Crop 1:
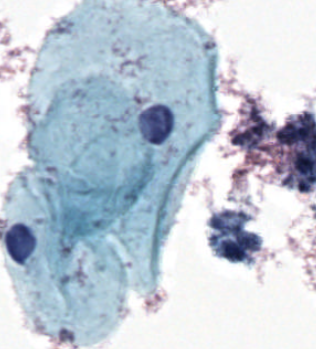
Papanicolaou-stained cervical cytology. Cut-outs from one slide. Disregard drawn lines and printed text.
The finding here is intermediate squamous cell(s).
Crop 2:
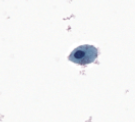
The finding here is squamous metaplasia.
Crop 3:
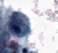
Squamous metaplasia. Category: non-neoplastic finding.